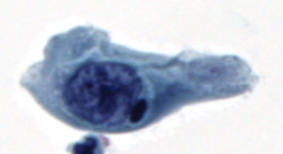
Pap test, light microscopy.
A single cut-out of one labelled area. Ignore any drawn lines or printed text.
Read as HSIL.